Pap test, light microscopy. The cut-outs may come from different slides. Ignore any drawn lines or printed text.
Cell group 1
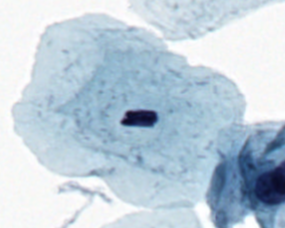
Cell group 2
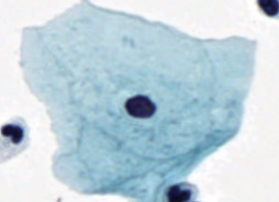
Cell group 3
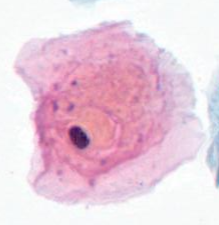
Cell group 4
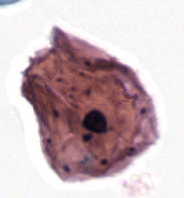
Cell group 1: superficial squamous cell(s)
Cell group 2: superficial squamous cell(s)
Cell group 3: superficial squamous cell(s)
Cell group 4: superficial squamous cell(s)